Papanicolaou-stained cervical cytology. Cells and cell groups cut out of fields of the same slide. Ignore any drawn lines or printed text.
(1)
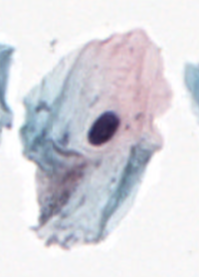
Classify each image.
This shows superficial squamous cell(s).
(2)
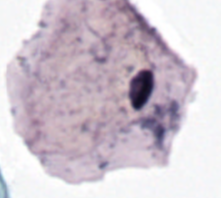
The finding here is superficial squamous cell(s).
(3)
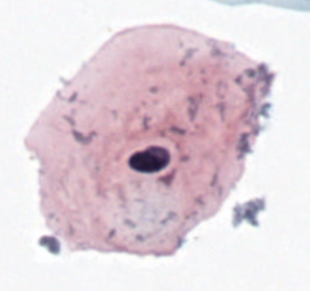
The finding here is superficial squamous cell(s).
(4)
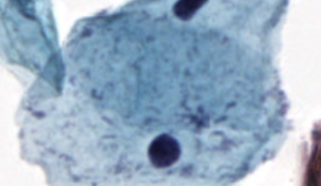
This shows superficial squamous cell(s).
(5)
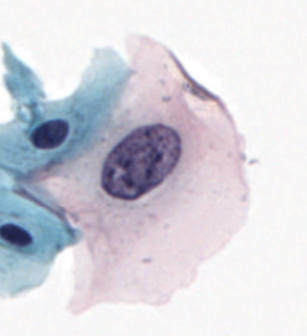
Atypical squamous cells of undetermined significance (ASC-US). Category: epithelial cell abnormality, squamous.